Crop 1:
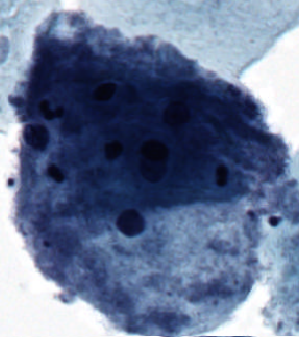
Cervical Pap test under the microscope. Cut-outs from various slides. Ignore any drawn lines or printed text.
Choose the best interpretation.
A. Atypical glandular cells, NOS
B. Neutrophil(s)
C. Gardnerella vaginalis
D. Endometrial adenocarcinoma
C. Gardnerella vaginalis
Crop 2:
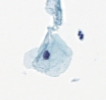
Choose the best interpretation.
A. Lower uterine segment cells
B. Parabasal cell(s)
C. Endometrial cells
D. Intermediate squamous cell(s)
D. Intermediate squamous cell(s)
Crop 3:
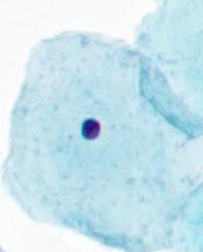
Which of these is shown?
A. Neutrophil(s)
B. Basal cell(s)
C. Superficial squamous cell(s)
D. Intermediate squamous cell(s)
C. Superficial squamous cell(s)